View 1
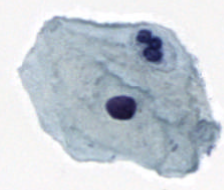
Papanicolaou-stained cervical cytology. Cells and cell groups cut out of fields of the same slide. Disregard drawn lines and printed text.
Superficial squamous cell(s). Category: normal cellular component.
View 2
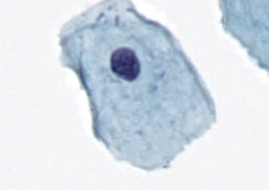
Interpretation: intermediate squamous cell(s).
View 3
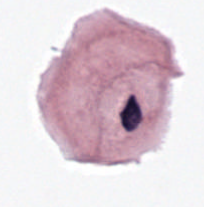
Interpretation: superficial squamous cell(s).